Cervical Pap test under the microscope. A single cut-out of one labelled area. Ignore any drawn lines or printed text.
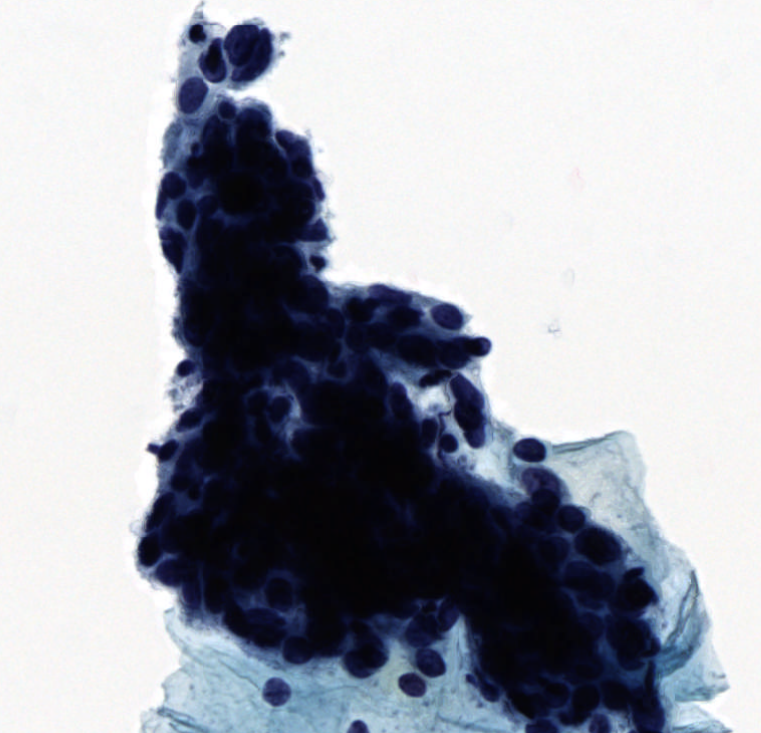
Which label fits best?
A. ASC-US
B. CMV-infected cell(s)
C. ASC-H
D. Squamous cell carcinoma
C. ASC-H